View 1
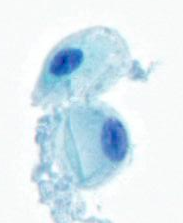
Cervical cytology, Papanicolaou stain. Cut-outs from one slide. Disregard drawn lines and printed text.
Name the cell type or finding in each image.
This shows parabasal cell(s).
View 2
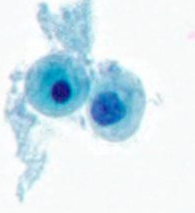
Interpretation: parabasal cell(s).
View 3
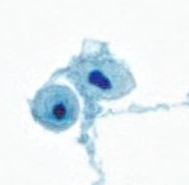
Read as parabasal cell(s).
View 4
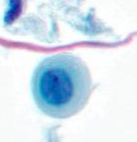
Seen here: parabasal cell(s) (category: normal cellular component).